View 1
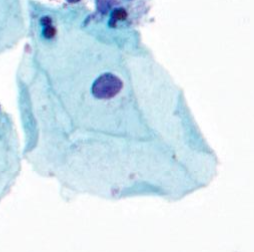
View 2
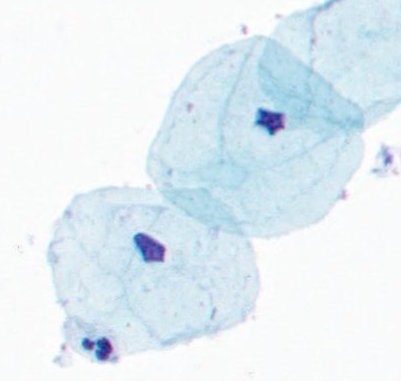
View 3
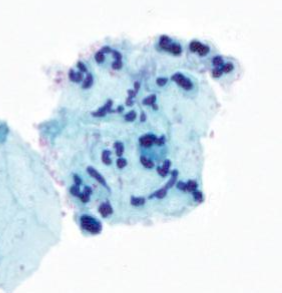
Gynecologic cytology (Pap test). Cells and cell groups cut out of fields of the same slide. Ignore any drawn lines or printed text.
View 1: intermediate squamous cell(s)
View 2: intermediate squamous cell(s)
View 3: polymorphonuclear neutrophil(s)